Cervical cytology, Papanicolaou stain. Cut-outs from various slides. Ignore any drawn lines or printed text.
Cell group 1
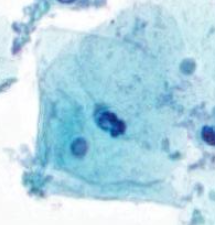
Finding: superficial squamous cell(s)
Category: normal cellular component
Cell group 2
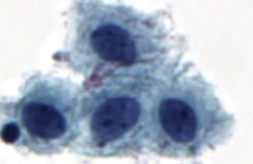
Finding: intermediate squamous cell(s)
Category: normal cellular component
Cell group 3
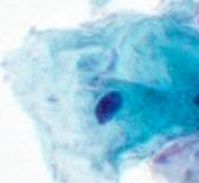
Finding: superficial squamous cell(s)
Category: normal cellular component
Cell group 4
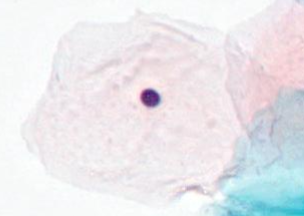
Finding: superficial squamous cell(s)
Category: normal cellular component
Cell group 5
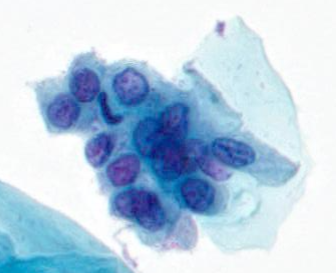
Finding: squamous metaplasia
Category: non-neoplastic finding
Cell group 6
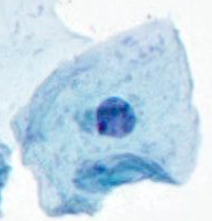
Finding: ASC-US
Category: epithelial cell abnormality, squamous